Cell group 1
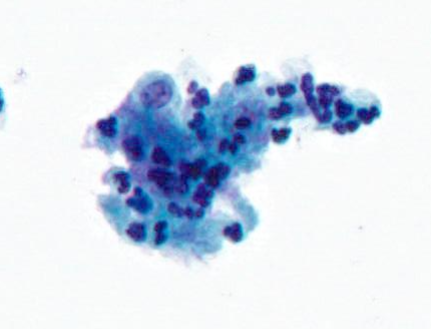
Cervical Pap test under the microscope.
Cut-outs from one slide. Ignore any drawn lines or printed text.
Read as polymorphonuclear neutrophil(s).
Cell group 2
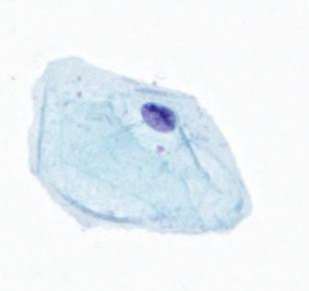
Intermediate squamous cell(s). Category: normal cellular component.
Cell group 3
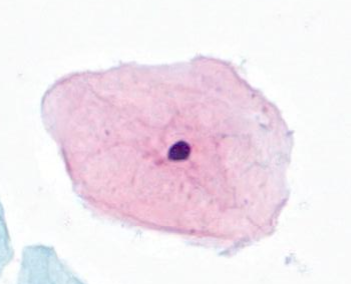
Interpretation: superficial squamous cell(s).
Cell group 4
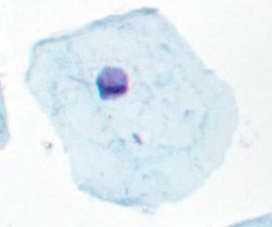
The finding here is intermediate squamous cell(s).
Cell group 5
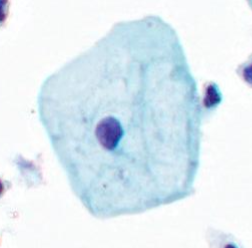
Read as intermediate squamous cell(s).